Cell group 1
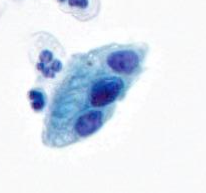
Cervical Pap test under the microscope.
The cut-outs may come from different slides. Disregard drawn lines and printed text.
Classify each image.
This shows endocervical cell(s).
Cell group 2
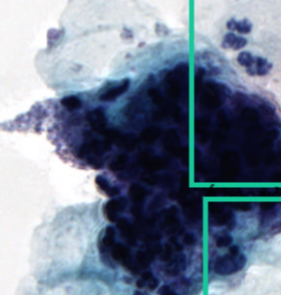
Interpretation: endocervical cell(s).
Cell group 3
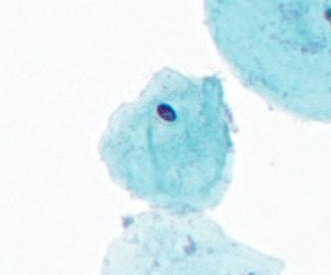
Seen here: superficial squamous cell(s) (category: normal cellular component).
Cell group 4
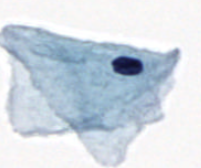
The finding here is superficial squamous cell(s).
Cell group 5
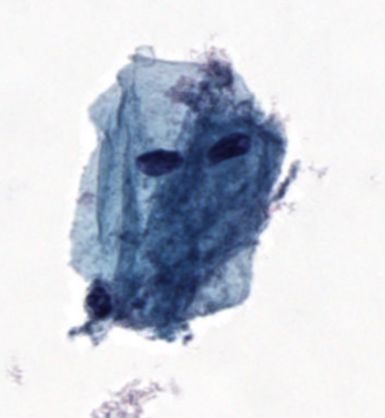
The finding here is intermediate squamous cell(s).